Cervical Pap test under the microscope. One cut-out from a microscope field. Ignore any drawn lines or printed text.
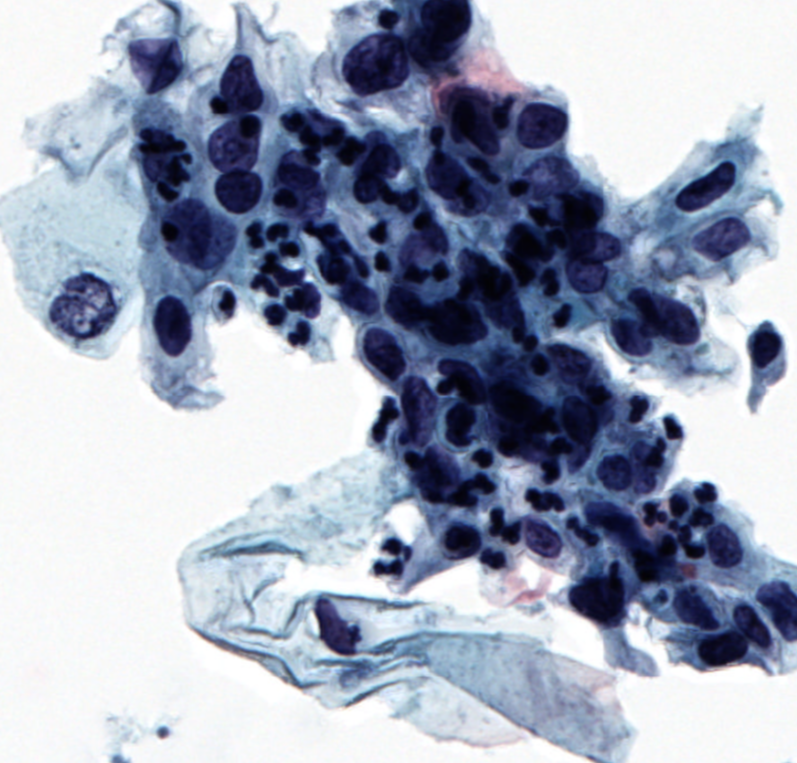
Interpretation: high-grade squamous intraepithelial lesion (HSIL).